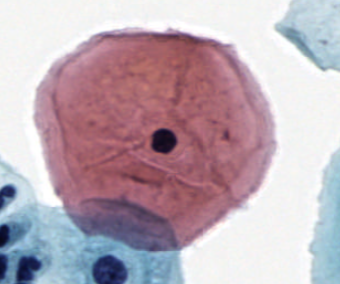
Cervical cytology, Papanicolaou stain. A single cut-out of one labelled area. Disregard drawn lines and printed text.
This shows superficial squamous cell(s).